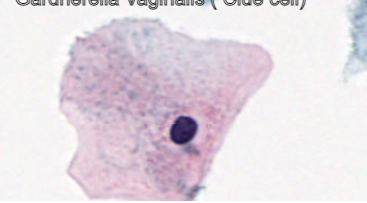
Gynecologic cytology (Pap test).
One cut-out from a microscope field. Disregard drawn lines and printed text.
Seen here: superficial squamous cell(s) (category: normal cellular component).